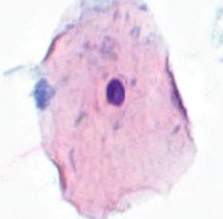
Cervical cytology, Papanicolaou stain.
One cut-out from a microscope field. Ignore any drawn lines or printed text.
Finding: superficial squamous cell(s)
Category: normal cellular component